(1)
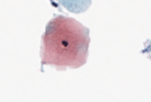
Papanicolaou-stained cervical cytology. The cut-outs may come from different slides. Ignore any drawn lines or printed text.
Read as superficial squamous cell(s).
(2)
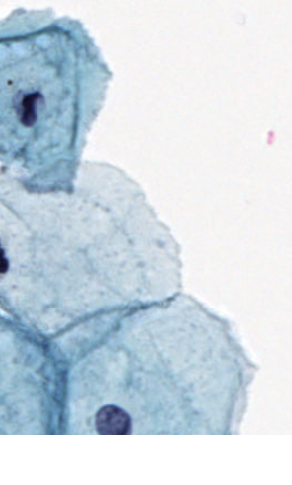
Intermediate squamous cell(s). Category: normal cellular component.
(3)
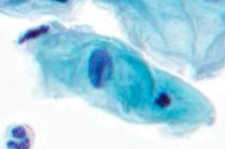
Seen here: intermediate squamous cell(s) (category: normal cellular component).
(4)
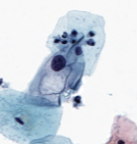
Seen here: LSIL (category: epithelial cell abnormality, squamous).
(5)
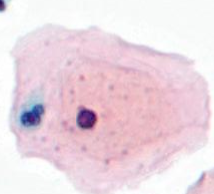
The finding here is superficial squamous cell(s).